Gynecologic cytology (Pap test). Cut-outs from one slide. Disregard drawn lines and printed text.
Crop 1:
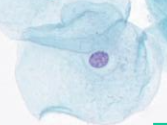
Read as intermediate squamous cell(s).
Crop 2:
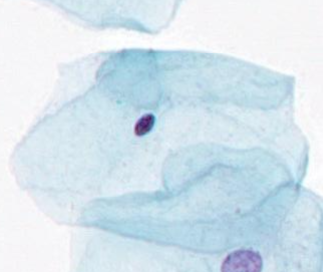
This shows superficial squamous cell(s).
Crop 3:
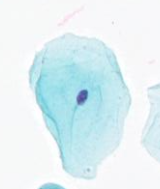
This shows intermediate squamous cell(s).